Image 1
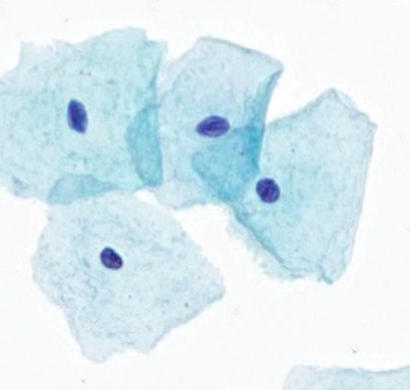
Gynecologic cytology (Pap test).
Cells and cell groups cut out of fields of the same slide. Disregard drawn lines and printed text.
{"finding": "intermediate squamous cell(s)", "category": "normal cellular component"}
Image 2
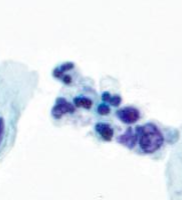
{"finding": "neutrophil(s)"}
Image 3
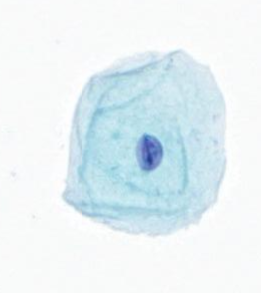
{"finding": "intermediate squamous cell(s)", "category": "normal cellular component"}
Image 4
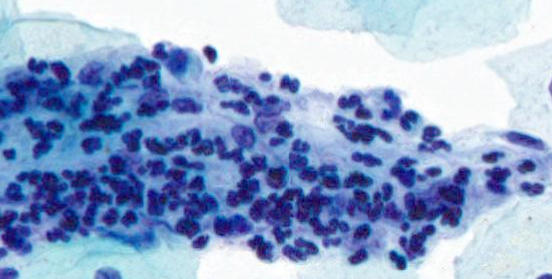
{"finding": "neutrophil(s)"}
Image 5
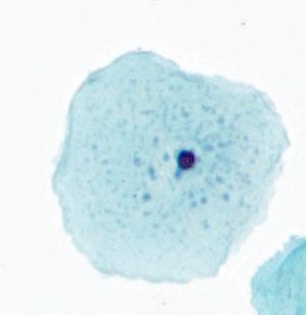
{"finding": "superficial squamous cell(s)", "category": "normal cellular component"}
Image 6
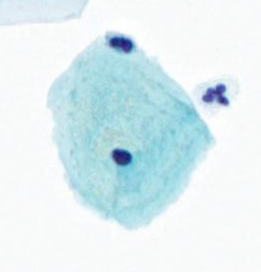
{"finding": "superficial squamous cell(s)", "category": "normal cellular component"}